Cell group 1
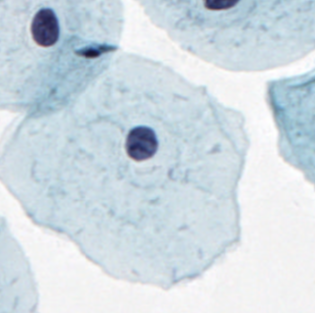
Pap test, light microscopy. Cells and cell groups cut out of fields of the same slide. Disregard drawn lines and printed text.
Seen here: intermediate squamous cell(s) (category: normal cellular component).
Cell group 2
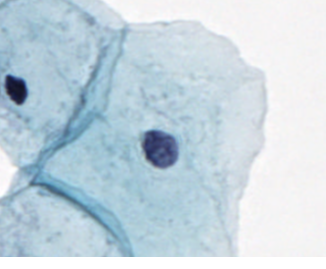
This shows intermediate squamous cell(s).